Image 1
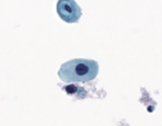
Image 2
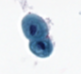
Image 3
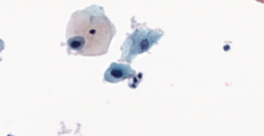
Cervical Pap test under the microscope.
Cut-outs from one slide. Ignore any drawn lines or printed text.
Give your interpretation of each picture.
Image 1: atypical squamous cells of undetermined significance (ASC-US)
Image 2: parabasal cell(s)
Image 3: atypical squamous cells, cannot exclude HSIL (ASC-H)